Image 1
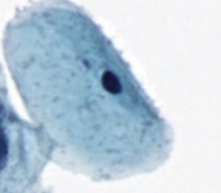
Cervical cytology, Papanicolaou stain.
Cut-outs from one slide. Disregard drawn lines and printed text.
{"finding": "superficial squamous cell(s)", "category": "normal cellular component"}
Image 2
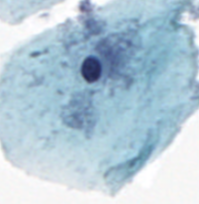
{"finding": "superficial squamous cell(s)", "category": "normal cellular component"}
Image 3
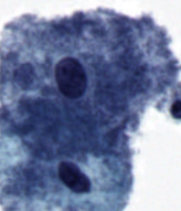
{"finding": "Gardnerella vaginalis", "category": "organism"}
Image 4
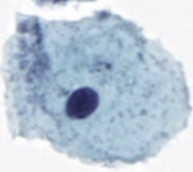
{"finding": "intermediate squamous cell(s)", "category": "normal cellular component"}
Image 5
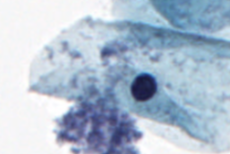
{"finding": "superficial squamous cell(s)", "category": "normal cellular component"}
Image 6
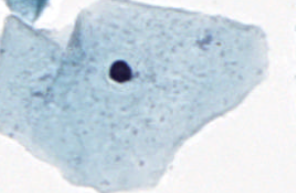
{"finding": "superficial squamous cell(s)", "category": "normal cellular component"}